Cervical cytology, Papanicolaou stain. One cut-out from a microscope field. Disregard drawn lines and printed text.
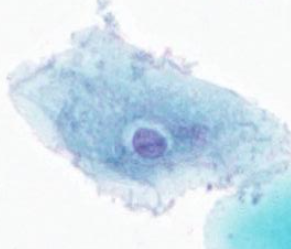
Finding: intermediate squamous cell(s)
Category: normal cellular component